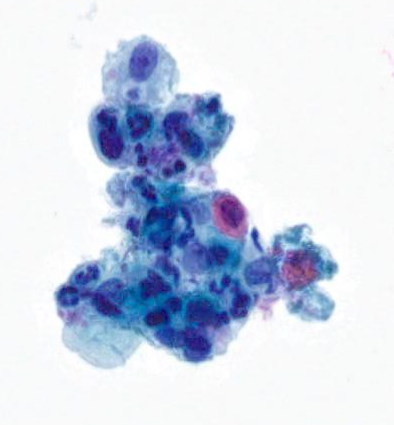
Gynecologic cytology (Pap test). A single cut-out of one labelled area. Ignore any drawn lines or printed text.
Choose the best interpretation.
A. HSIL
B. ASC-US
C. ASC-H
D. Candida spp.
A. HSIL